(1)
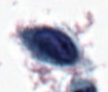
Pap test, light microscopy.
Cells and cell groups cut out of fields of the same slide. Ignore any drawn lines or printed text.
Interpretation: histiocyte(s).
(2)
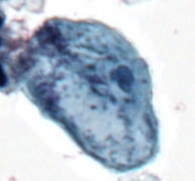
Intermediate squamous cell(s).
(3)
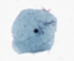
This shows superficial squamous cell(s).
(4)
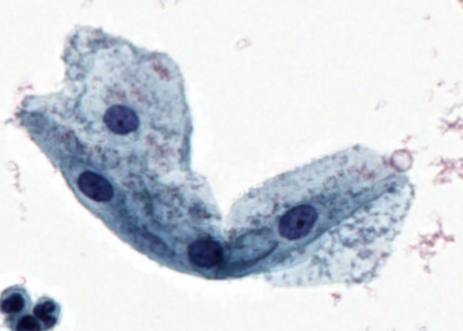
Squamous cell(s) with repair.
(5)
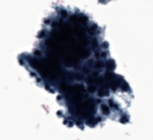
Atypical endometrial cells, not otherwise specified. Category: epithelial cell abnormality, glandular.
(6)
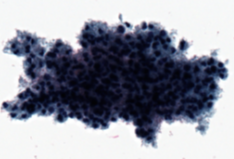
Read as neutrophil(s).